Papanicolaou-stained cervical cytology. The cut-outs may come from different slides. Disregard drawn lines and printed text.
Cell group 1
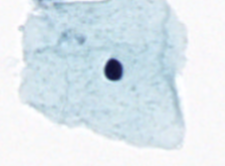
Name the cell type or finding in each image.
Read as superficial squamous cell(s).
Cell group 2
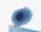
This shows squamous metaplasia.
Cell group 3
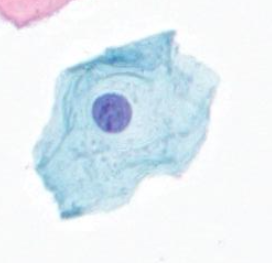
This shows intermediate squamous cell(s).
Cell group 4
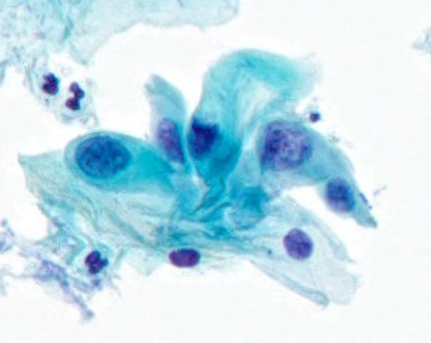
Read as high-grade squamous intraepithelial lesion (HSIL).
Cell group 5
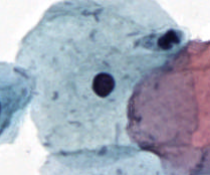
Read as superficial squamous cell(s).